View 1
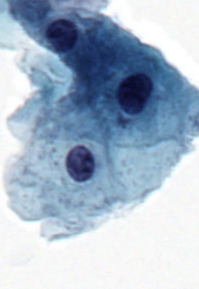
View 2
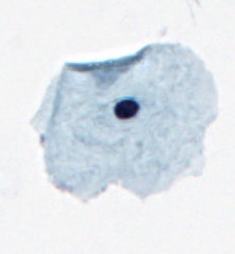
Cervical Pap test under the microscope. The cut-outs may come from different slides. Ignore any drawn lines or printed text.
View 1: intermediate squamous cell(s)
View 2: superficial squamous cell(s)